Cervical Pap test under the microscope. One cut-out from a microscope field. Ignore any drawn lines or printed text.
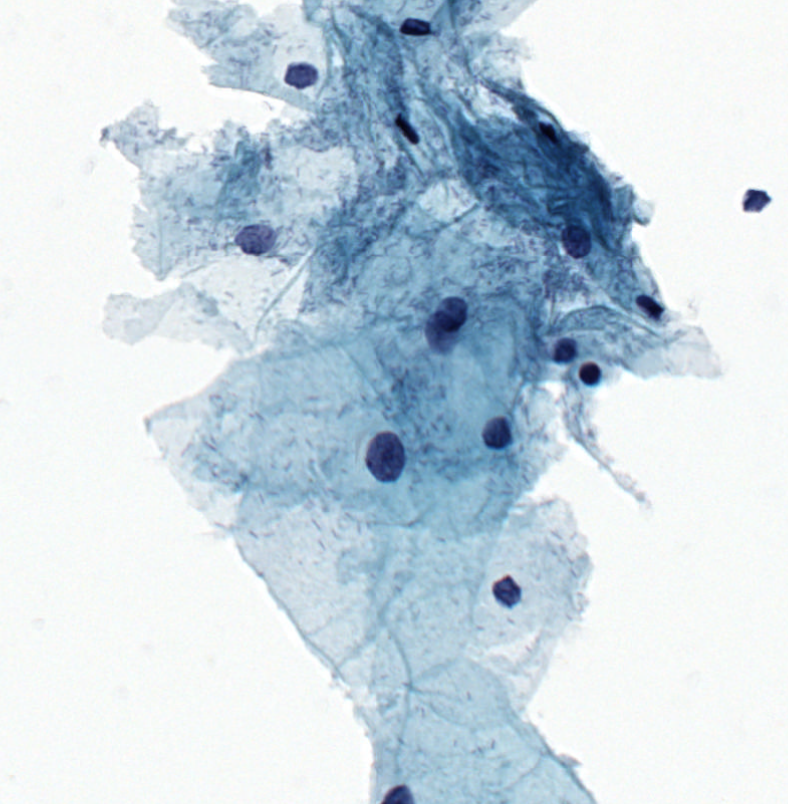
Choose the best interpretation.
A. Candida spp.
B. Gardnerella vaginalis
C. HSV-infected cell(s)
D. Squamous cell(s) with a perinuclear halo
B. Gardnerella vaginalis